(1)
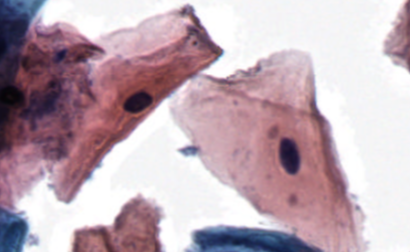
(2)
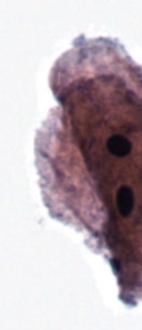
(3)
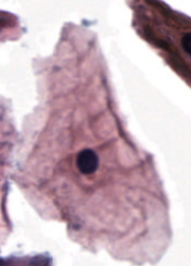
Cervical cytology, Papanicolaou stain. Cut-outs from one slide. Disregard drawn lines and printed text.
{"image_1": "superficial squamous cell(s)", "image_2": "superficial squamous cell(s)", "image_3": "superficial squamous cell(s)"}